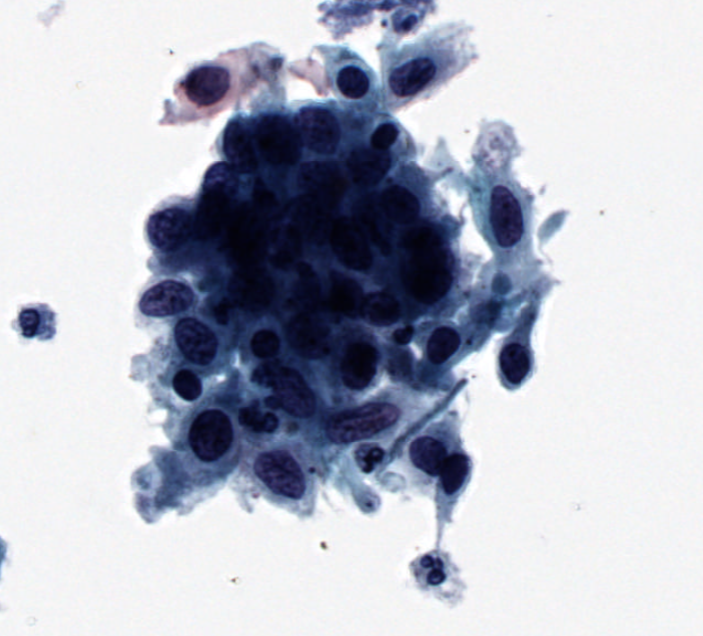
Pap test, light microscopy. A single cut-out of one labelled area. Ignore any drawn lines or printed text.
Finding: high-grade squamous intraepithelial lesion (HSIL)
Category: epithelial cell abnormality, squamous